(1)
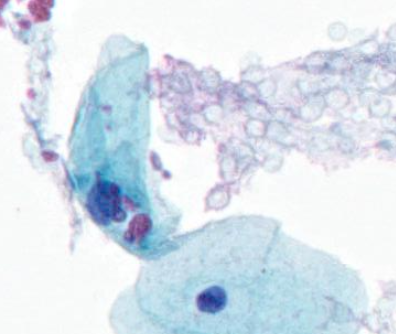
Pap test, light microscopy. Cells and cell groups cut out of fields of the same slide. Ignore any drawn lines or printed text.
Finding: intermediate squamous cell(s)
Category: normal cellular component
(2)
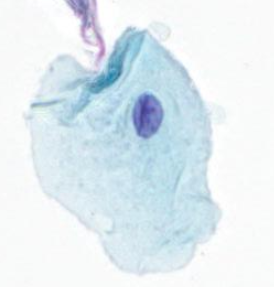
Finding: intermediate squamous cell(s)
Category: normal cellular component
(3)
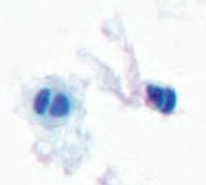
Finding: neutrophil(s)